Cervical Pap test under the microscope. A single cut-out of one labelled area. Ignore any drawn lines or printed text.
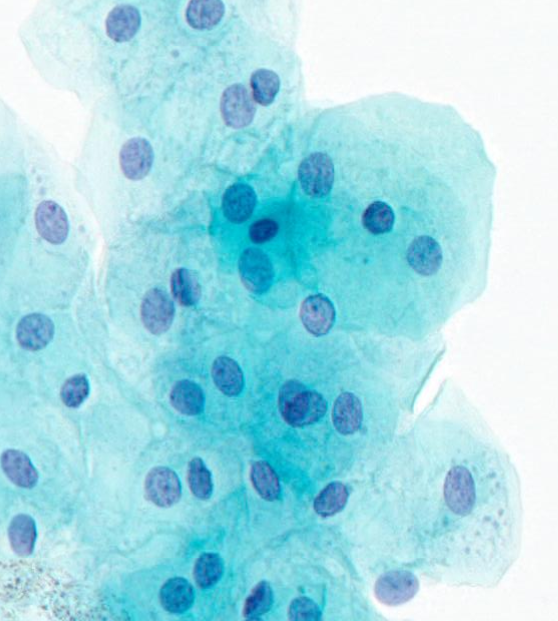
{"finding": "intermediate squamous cell(s)", "category": "normal cellular component"}